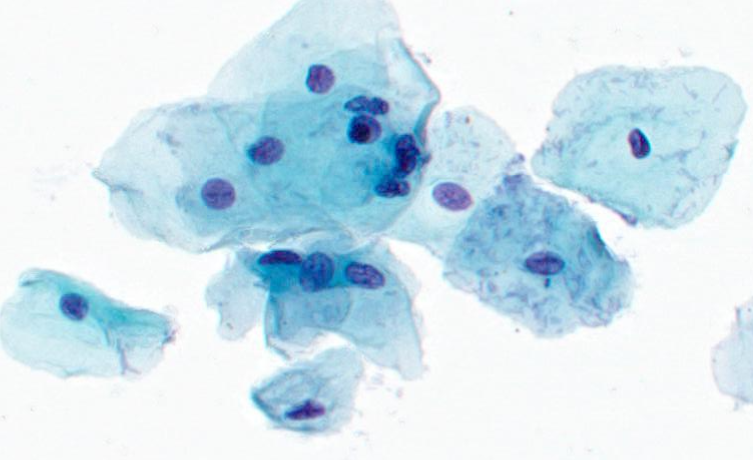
Gynecologic cytology (Pap test).
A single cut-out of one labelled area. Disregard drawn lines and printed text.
Intermediate squamous cell(s). Category: normal cellular component.